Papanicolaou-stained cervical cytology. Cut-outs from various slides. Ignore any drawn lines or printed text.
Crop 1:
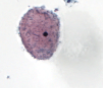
Seen here: superficial squamous cell(s) (category: normal cellular component).
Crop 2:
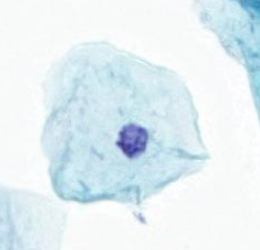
Superficial squamous cell(s). Category: normal cellular component.
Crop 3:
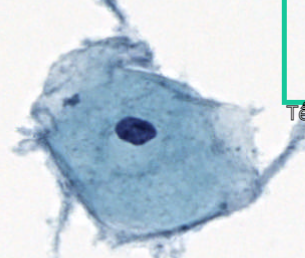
The finding here is intermediate squamous cell(s).
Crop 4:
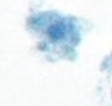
Trichomonas vaginalis.
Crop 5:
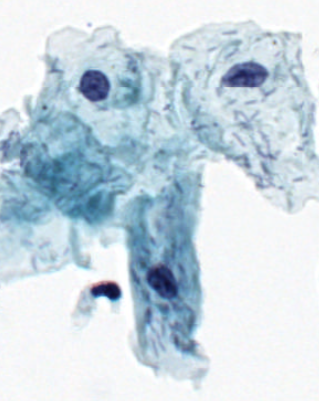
The finding here is intermediate squamous cell(s).
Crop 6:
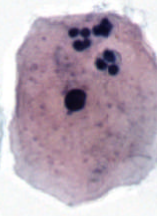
Read as superficial squamous cell(s).